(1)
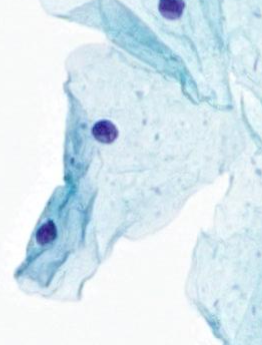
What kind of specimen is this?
Papanicolaou-stained cervical cytology.
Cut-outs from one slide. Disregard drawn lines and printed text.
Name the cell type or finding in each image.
The finding here is atypical squamous cells of undetermined significance (ASC-US).
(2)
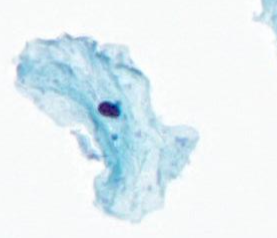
The finding here is superficial squamous cell(s).
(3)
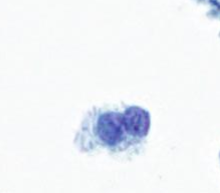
The finding here is histiocyte(s).
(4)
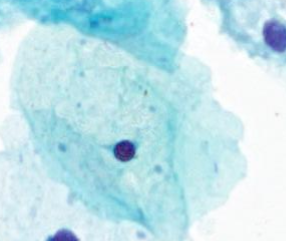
Read as superficial squamous cell(s).
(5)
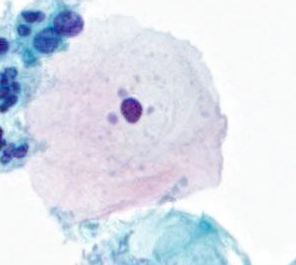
Superficial squamous cell(s).